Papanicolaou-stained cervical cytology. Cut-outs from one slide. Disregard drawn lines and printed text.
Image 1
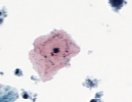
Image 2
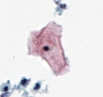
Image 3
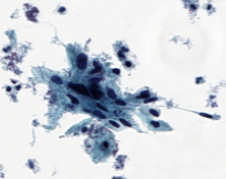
Image 1: superficial squamous cell(s)
Image 2: superficial squamous cell(s)
Image 3: squamous cell carcinoma